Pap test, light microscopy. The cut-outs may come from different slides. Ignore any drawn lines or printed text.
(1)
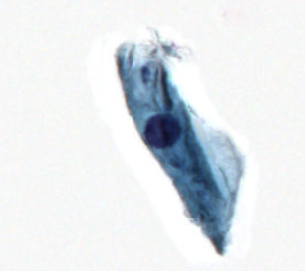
{"finding": "intermediate squamous cell(s)", "category": "normal cellular component"}
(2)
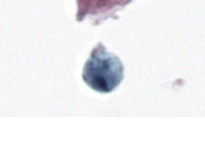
{"finding": "Trichomonas vaginalis", "category": "organism"}
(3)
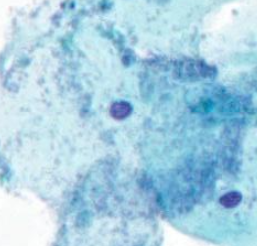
{"finding": "Gardnerella vaginalis", "category": "organism"}